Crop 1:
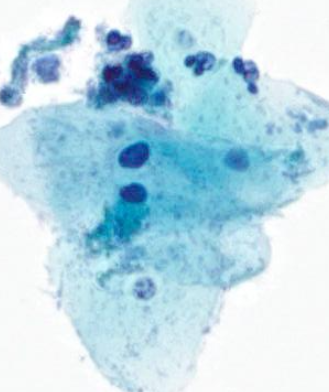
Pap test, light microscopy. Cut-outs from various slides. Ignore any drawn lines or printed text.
{"finding": "ASC-US", "category": "epithelial cell abnormality, squamous"}
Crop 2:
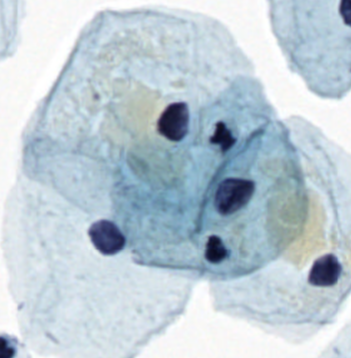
{"finding": "intermediate squamous cell(s)", "category": "normal cellular component"}